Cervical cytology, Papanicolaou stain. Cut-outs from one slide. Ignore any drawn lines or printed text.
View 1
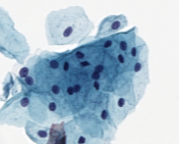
Read as intermediate squamous cell(s).
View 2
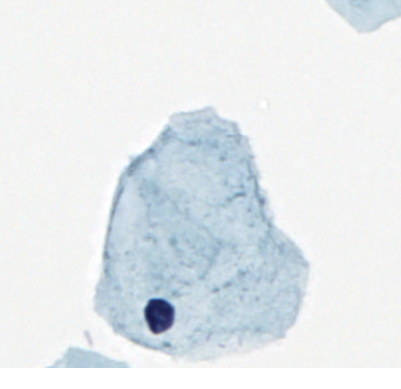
Intermediate squamous cell(s). Category: normal cellular component.
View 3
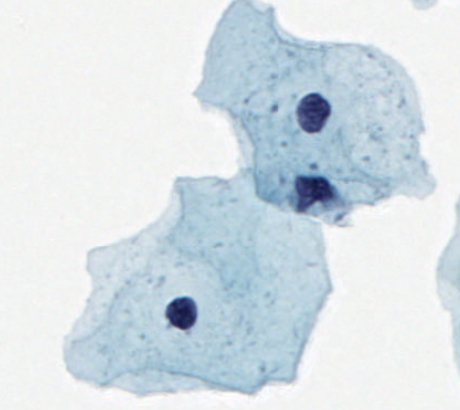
Seen here: intermediate squamous cell(s) (category: normal cellular component).
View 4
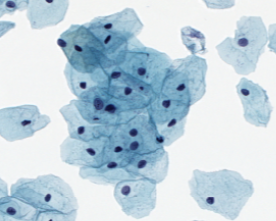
This shows intermediate squamous cell(s).
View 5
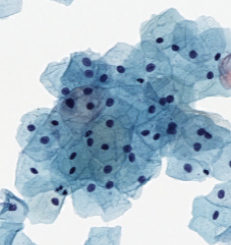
Intermediate squamous cell(s). Category: normal cellular component.
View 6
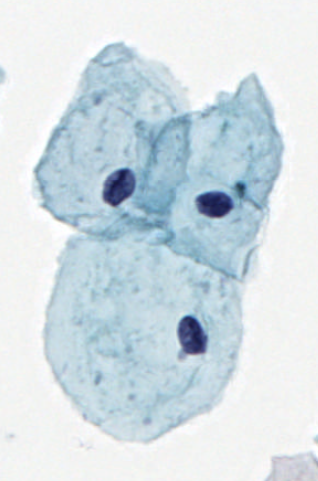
Seen here: intermediate squamous cell(s) (category: normal cellular component).